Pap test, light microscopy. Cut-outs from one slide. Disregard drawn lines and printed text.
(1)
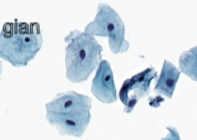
Finding: intermediate squamous cell(s)
Category: normal cellular component
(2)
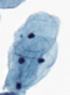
Finding: intermediate squamous cell(s)
Category: normal cellular component
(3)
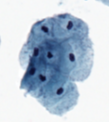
Finding: intermediate squamous cell(s)
Category: normal cellular component
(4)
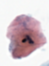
Finding: superficial squamous cell(s)
Category: normal cellular component
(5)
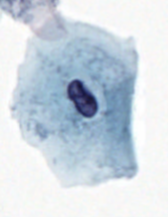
Finding: intermediate squamous cell(s)
Category: normal cellular component
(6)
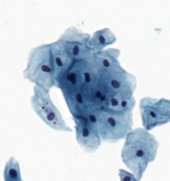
Finding: intermediate squamous cell(s)
Category: normal cellular component